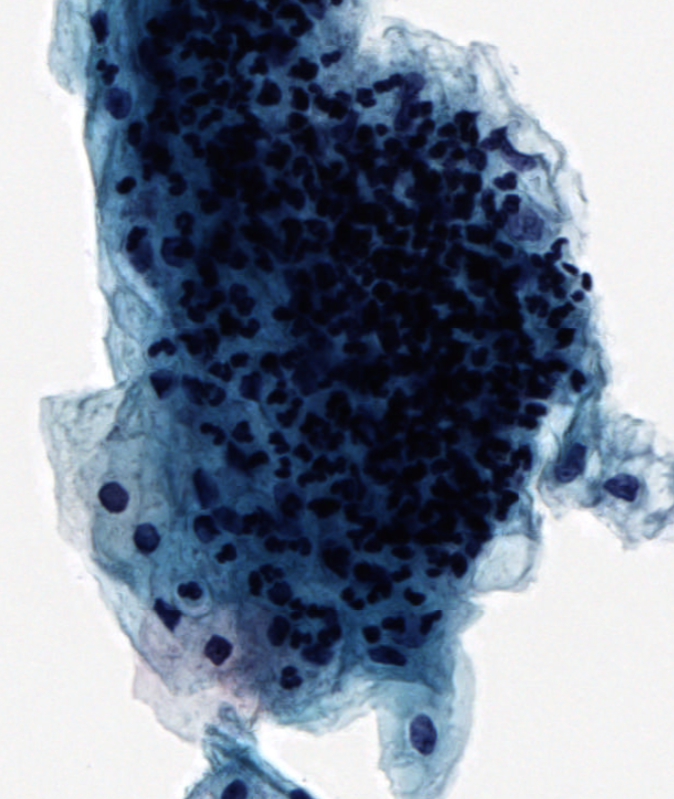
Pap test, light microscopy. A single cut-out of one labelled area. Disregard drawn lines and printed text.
{"finding": "neutrophil(s)"}